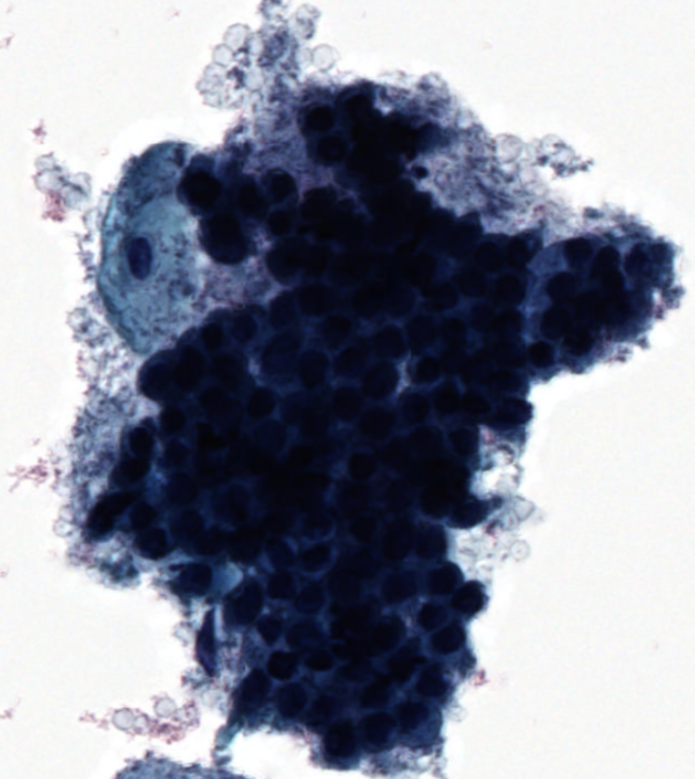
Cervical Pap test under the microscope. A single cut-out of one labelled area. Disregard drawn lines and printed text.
Read as endocervical glandular cell(s).